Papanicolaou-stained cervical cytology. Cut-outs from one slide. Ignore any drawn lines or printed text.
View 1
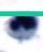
Neutrophil(s).
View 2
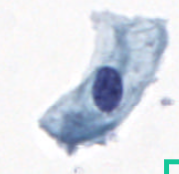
This shows intermediate squamous cell(s).
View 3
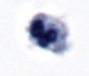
Neutrophil(s).
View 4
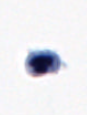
Interpretation: neutrophil(s).
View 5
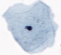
Seen here: superficial squamous cell(s) (category: normal cellular component).